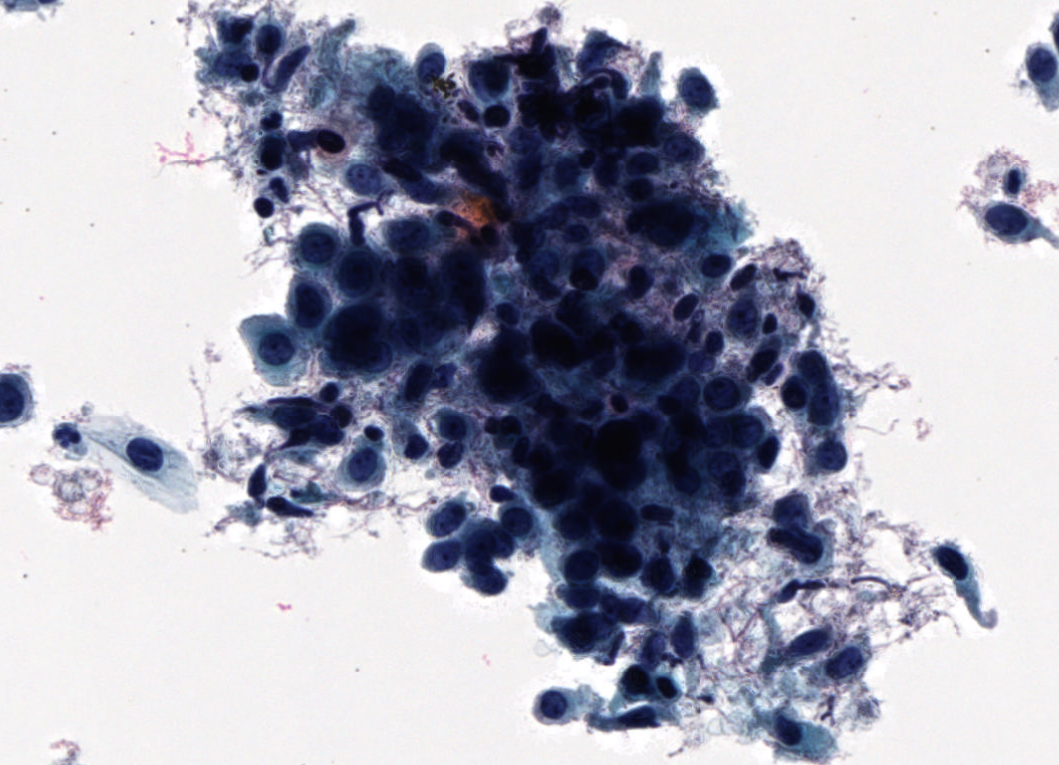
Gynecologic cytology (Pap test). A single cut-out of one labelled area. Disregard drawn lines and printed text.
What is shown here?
Seen here: squamous cell carcinoma (category: epithelial cell abnormality, squamous).